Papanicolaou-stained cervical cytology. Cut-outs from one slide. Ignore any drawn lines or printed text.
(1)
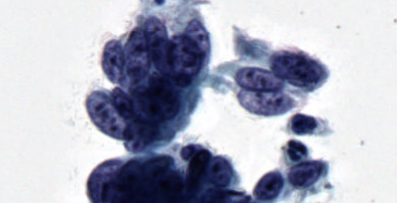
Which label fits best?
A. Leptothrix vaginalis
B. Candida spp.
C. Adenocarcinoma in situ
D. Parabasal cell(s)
C. Adenocarcinoma in situ
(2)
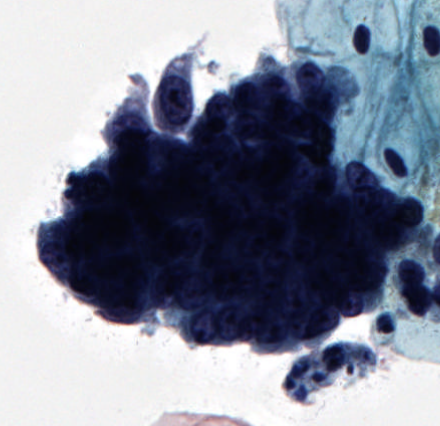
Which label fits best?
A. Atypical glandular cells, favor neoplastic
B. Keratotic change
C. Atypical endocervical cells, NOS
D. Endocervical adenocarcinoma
A. Atypical glandular cells, favor neoplastic
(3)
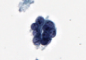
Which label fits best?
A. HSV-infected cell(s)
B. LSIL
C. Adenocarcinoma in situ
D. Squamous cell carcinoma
C. Adenocarcinoma in situ